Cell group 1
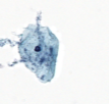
Gynecologic cytology (Pap test).
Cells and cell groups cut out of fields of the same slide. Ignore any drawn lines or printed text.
{"finding": "Gardnerella vaginalis", "category": "organism"}
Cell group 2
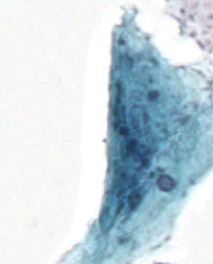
{"finding": "Gardnerella vaginalis", "category": "organism"}